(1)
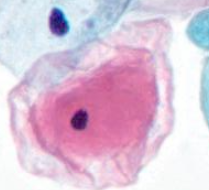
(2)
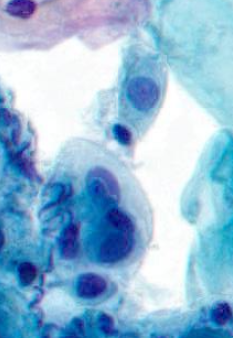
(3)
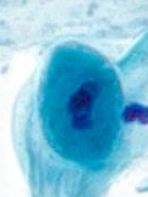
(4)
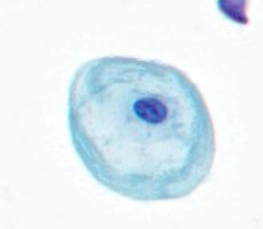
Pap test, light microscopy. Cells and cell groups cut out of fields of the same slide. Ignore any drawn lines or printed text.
Image 1: superficial squamous cell(s)
Image 2: squamous metaplasia
Image 3: squamous metaplasia
Image 4: intermediate squamous cell(s)